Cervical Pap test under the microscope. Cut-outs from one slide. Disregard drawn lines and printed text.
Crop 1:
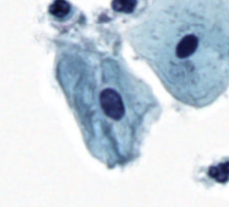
Intermediate squamous cell(s).
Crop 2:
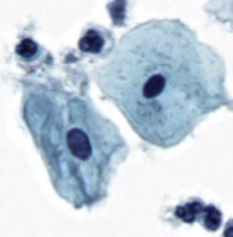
Intermediate squamous cell(s). Category: normal cellular component.
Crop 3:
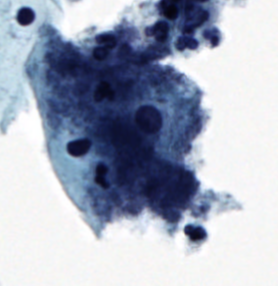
Gardnerella vaginalis. Category: organism.